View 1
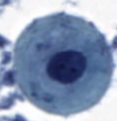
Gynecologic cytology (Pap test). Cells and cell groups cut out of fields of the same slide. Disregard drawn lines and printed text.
{"finding": "parabasal cell(s)", "category": "normal cellular component"}
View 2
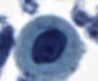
{"finding": "parabasal cell(s)", "category": "normal cellular component"}
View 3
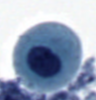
{"finding": "parabasal cell(s)", "category": "normal cellular component"}